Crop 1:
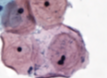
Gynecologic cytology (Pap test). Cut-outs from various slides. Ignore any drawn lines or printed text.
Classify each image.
Superficial squamous cell(s).
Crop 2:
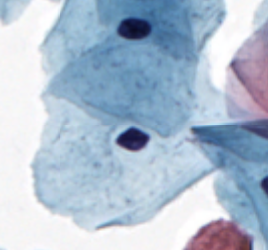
Read as intermediate squamous cell(s).
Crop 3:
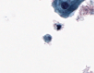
This shows Trichomonas vaginalis.
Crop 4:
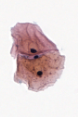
This shows superficial squamous cell(s).